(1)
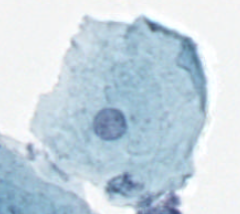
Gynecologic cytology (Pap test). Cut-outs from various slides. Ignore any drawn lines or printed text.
Finding: intermediate squamous cell(s)
Category: normal cellular component
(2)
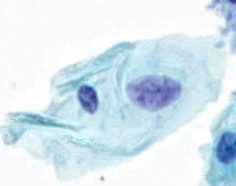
Finding: atypical squamous cells of undetermined significance (ASC-US)
Category: epithelial cell abnormality, squamous
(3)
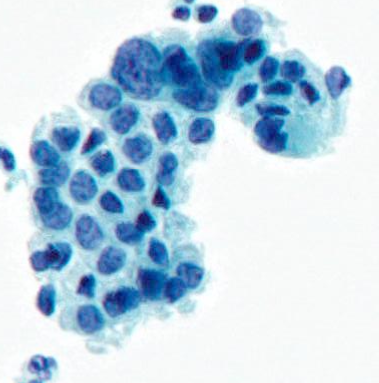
Finding: high-grade squamous intraepithelial lesion (HSIL)
Category: epithelial cell abnormality, squamous